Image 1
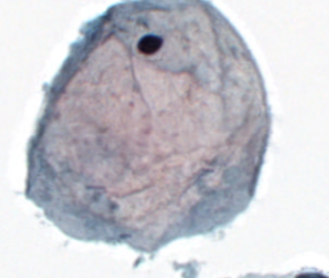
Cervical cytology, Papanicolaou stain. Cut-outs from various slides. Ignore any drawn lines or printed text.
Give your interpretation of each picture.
The finding here is superficial squamous cell(s).
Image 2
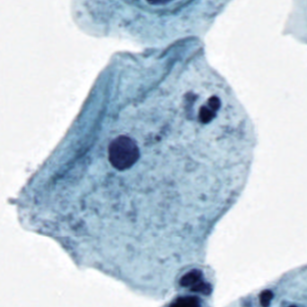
The finding here is intermediate squamous cell(s).
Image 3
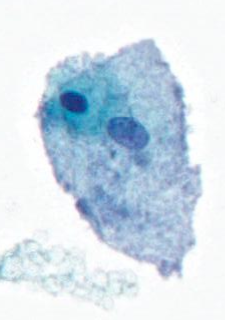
Gardnerella vaginalis. Category: organism.
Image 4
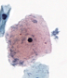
Seen here: superficial squamous cell(s) (category: normal cellular component).
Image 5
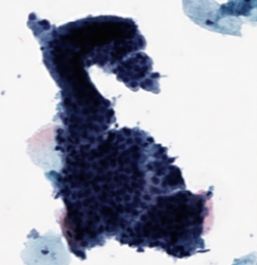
The finding here is endometrial cells.